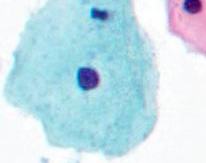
Pap test, light microscopy.
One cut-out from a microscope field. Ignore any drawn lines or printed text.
Finding: superficial squamous cell(s)
Category: normal cellular component